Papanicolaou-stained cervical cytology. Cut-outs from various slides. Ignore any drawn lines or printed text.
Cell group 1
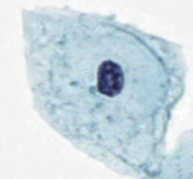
{"finding": "intermediate squamous cell(s)", "category": "normal cellular component"}
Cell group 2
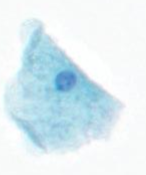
{"finding": "intermediate squamous cell(s)", "category": "normal cellular component"}
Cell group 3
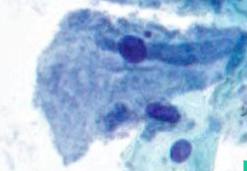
{"finding": "Gardnerella vaginalis", "category": "organism"}
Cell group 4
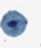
{"finding": "parabasal cell(s)", "category": "normal cellular component"}
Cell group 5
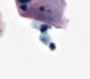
{"finding": "Trichomonas vaginalis", "category": "organism"}